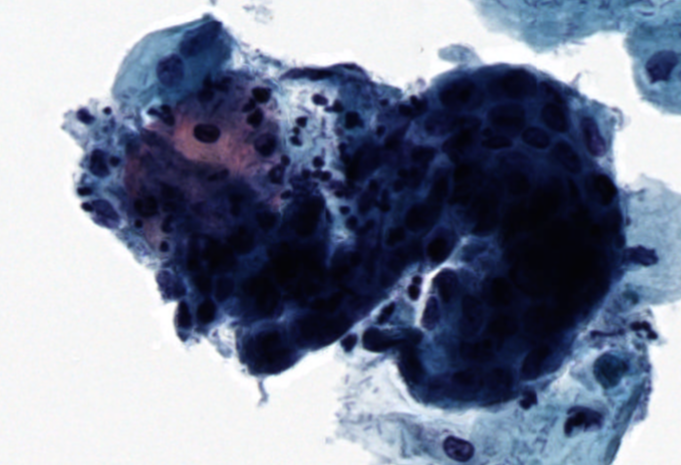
Gynecologic cytology (Pap test).
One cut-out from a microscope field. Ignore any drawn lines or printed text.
The finding here is lower uterine segment cells.